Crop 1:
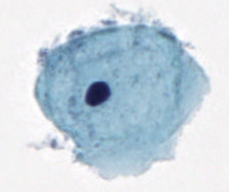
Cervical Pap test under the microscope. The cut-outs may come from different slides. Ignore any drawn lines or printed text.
Superficial squamous cell(s). Category: normal cellular component.
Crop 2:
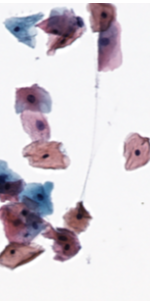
The finding here is fungal organisms morphologically consistent with Candida spp.
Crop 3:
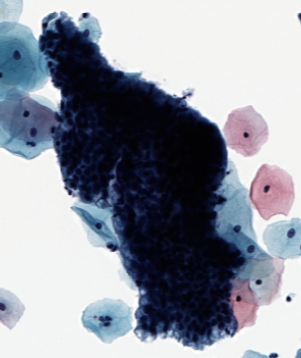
This shows endometrial cells.
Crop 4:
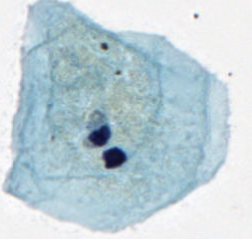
This shows superficial squamous cell(s).